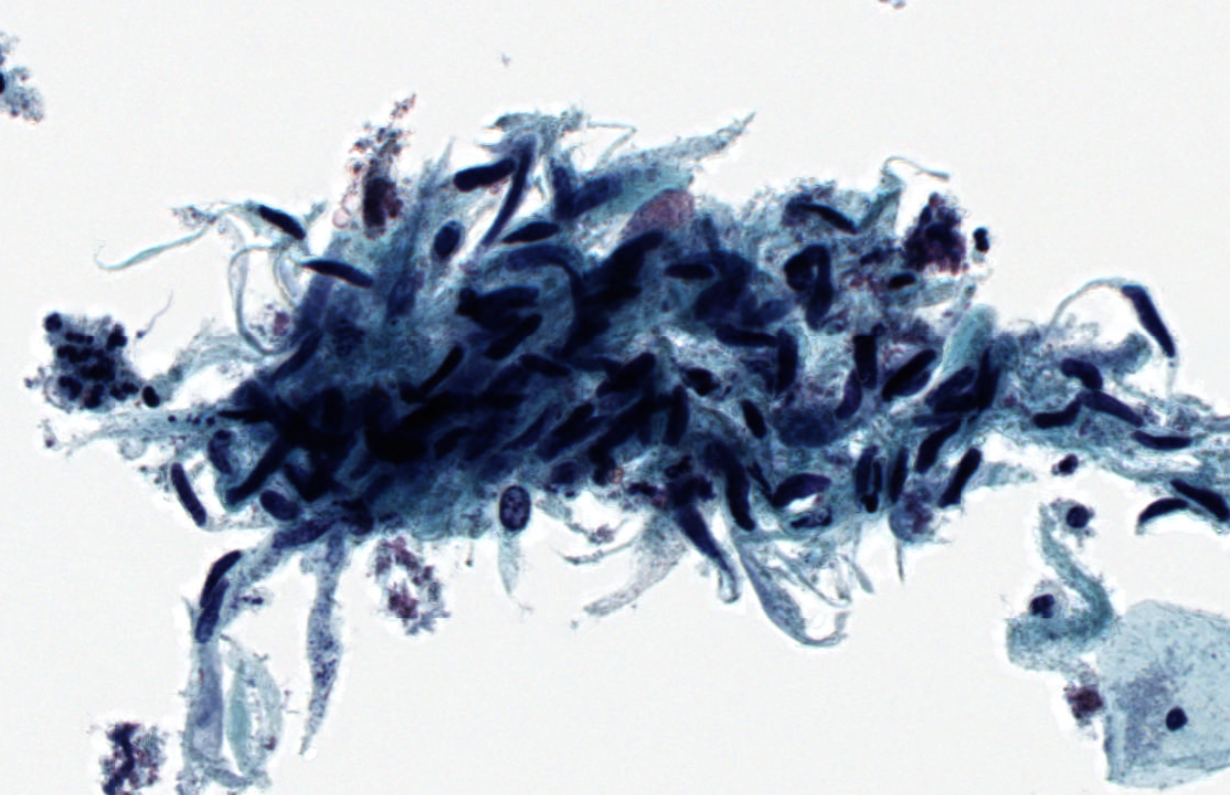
Pap test, light microscopy.
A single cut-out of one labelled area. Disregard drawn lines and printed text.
Finding: squamous cell carcinoma (SCC)
Category: epithelial cell abnormality, squamous